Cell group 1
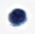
Cervical Pap test under the microscope.
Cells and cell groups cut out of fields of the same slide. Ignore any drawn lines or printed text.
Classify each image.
Read as ASC-H.
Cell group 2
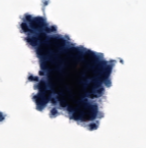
Interpretation: atypical glandular cells, not otherwise specified (AGC-NOS).
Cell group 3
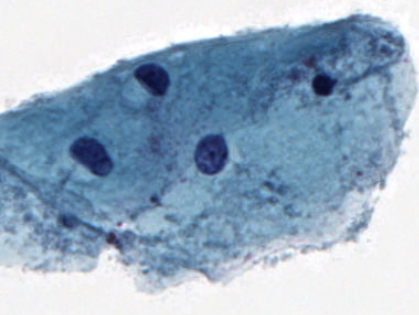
Read as intermediate squamous cell(s).
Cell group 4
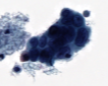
Interpretation: ASC-H.
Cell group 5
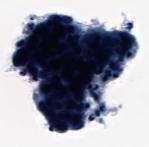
ASC-H. Category: epithelial cell abnormality, squamous.
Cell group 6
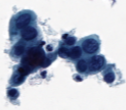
Read as ASC-H.